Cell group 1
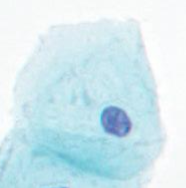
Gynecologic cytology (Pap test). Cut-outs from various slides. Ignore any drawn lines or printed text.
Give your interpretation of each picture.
Interpretation: intermediate squamous cell(s).
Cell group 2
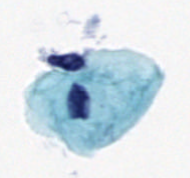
Read as intermediate squamous cell(s).
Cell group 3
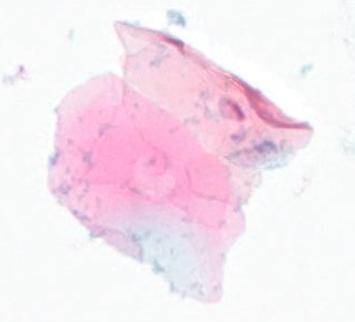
Read as superficial squamous cell(s).